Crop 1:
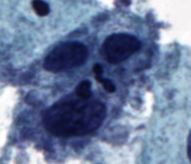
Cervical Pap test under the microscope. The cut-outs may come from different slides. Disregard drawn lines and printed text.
Finding: LSIL
Category: epithelial cell abnormality, squamous
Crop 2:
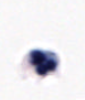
Finding: neutrophil(s)
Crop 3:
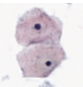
Finding: superficial squamous cell(s)
Category: normal cellular component
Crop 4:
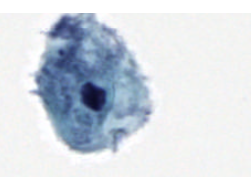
Finding: shift in flora suggestive of bacterial vaginosis
Category: organism